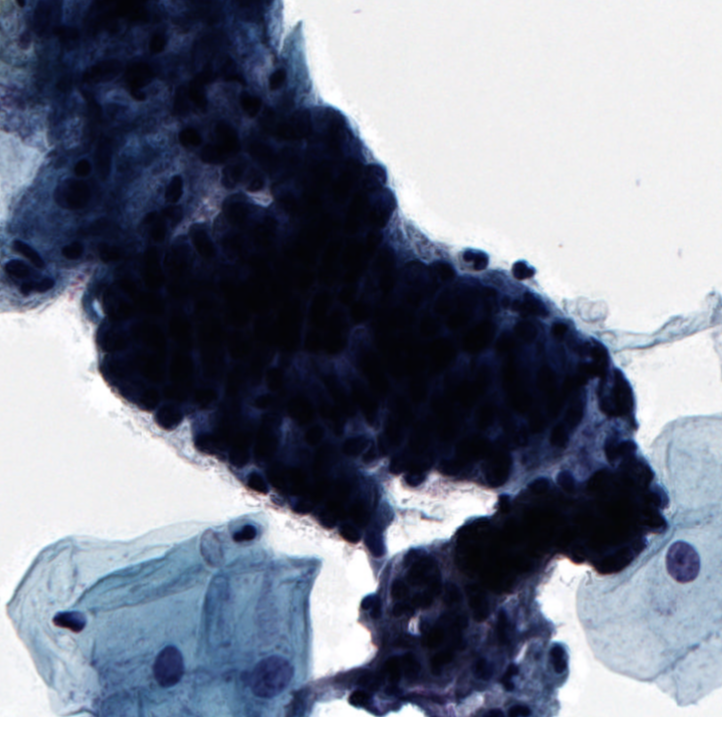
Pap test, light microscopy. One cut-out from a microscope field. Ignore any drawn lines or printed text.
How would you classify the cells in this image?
Endometrial cells.